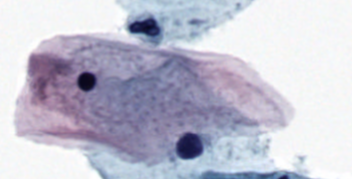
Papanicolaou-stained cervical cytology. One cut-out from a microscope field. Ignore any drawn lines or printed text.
Superficial squamous cell(s). Category: normal cellular component.